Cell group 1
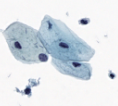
Gynecologic cytology (Pap test).
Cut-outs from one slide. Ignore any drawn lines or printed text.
{"finding": "superficial squamous cell(s)", "category": "normal cellular component"}
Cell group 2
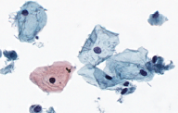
{"finding": "superficial squamous cell(s)", "category": "normal cellular component"}
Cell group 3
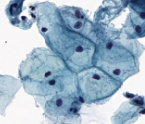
{"finding": "superficial squamous cell(s)", "category": "normal cellular component"}
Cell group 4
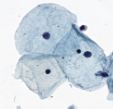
{"finding": "superficial squamous cell(s)", "category": "normal cellular component"}
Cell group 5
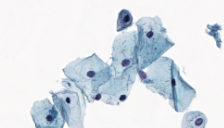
{"finding": "superficial squamous cell(s)", "category": "normal cellular component"}
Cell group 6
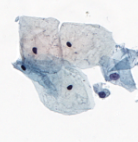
{"finding": "superficial squamous cell(s)", "category": "normal cellular component"}
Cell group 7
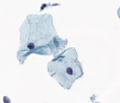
{"finding": "superficial squamous cell(s)", "category": "normal cellular component"}
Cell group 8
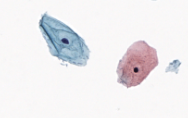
{"finding": "superficial squamous cell(s)", "category": "normal cellular component"}